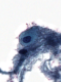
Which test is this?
Gynecologic cytology (Pap test).
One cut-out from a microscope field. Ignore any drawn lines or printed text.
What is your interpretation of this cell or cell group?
Squamous metaplasia. Category: non-neoplastic finding.